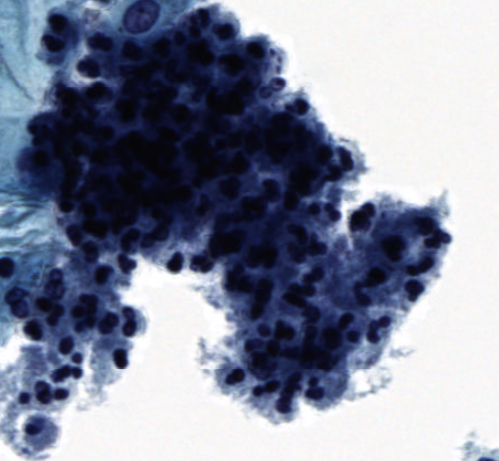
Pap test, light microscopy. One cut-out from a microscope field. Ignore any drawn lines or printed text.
Neutrophil(s).